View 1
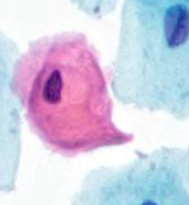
Papanicolaou-stained cervical cytology.
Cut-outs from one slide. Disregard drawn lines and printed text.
Finding: superficial squamous cell(s)
Category: normal cellular component
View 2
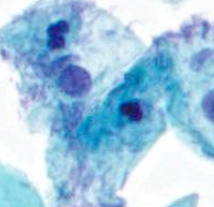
Finding: shift in flora suggestive of bacterial vaginosis
Category: organism
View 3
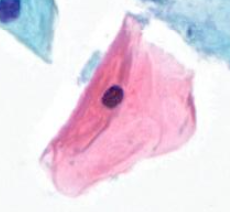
Finding: superficial squamous cell(s)
Category: normal cellular component
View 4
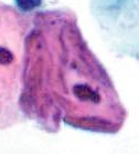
Finding: superficial squamous cell(s)
Category: normal cellular component
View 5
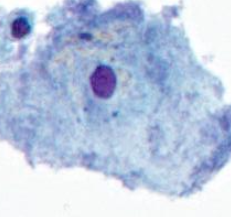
Finding: shift in flora suggestive of bacterial vaginosis
Category: organism
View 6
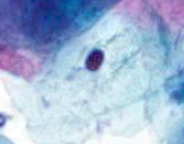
Finding: superficial squamous cell(s)
Category: normal cellular component